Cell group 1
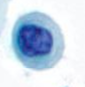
Gynecologic cytology (Pap test).
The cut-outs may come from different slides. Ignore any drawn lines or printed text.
The finding here is atypical squamous cells, cannot exclude HSIL (ASC-H).
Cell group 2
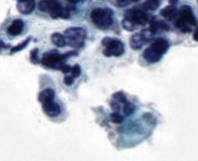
Interpretation: polymorphonuclear neutrophil(s).
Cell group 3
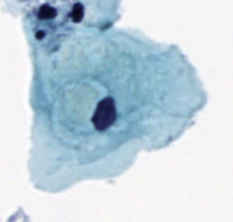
Read as intermediate squamous cell(s).
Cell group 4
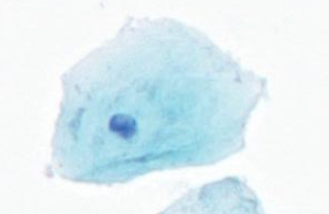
Seen here: intermediate squamous cell(s) (category: normal cellular component).
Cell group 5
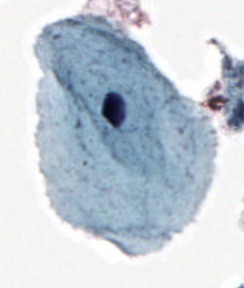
Read as intermediate squamous cell(s).
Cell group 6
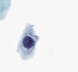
Interpretation: atypical squamous cells of undetermined significance (ASC-US).